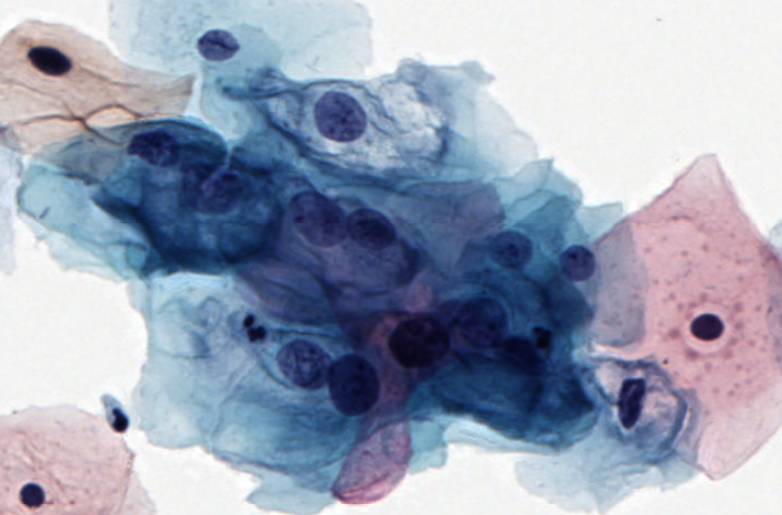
Gynecologic cytology (Pap test).
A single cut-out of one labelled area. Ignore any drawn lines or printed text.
Finding: atypical squamous cells of undetermined significance (ASC-US)
Category: epithelial cell abnormality, squamous